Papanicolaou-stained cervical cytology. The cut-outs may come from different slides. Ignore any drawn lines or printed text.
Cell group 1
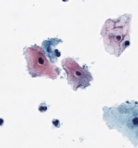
Finding: squamous cell(s) with a perinuclear halo
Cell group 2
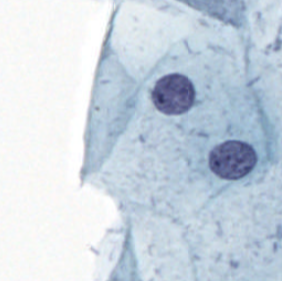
Finding: intermediate squamous cell(s)
Category: normal cellular component
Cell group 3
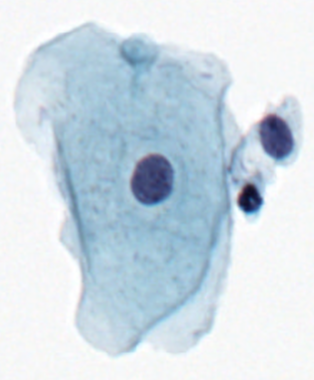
Finding: intermediate squamous cell(s)
Category: normal cellular component
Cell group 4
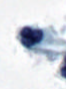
Finding: neutrophil(s)